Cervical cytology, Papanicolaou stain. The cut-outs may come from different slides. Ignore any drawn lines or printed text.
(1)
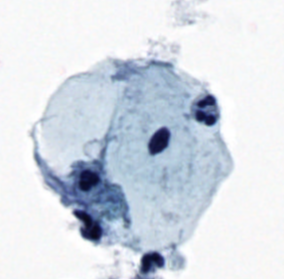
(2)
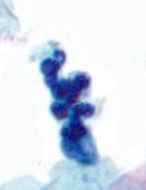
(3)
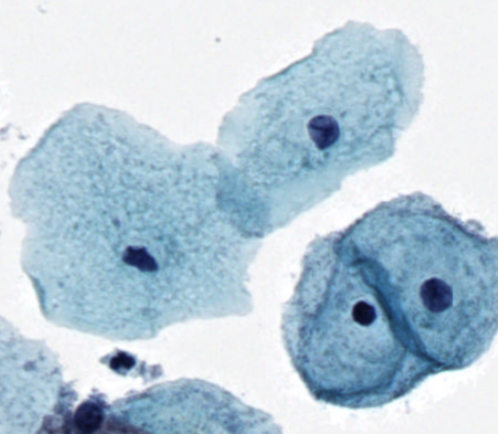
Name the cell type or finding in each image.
Image 1: superficial squamous cell(s)
Image 2: polymorphonuclear neutrophil(s)
Image 3: intermediate squamous cell(s)